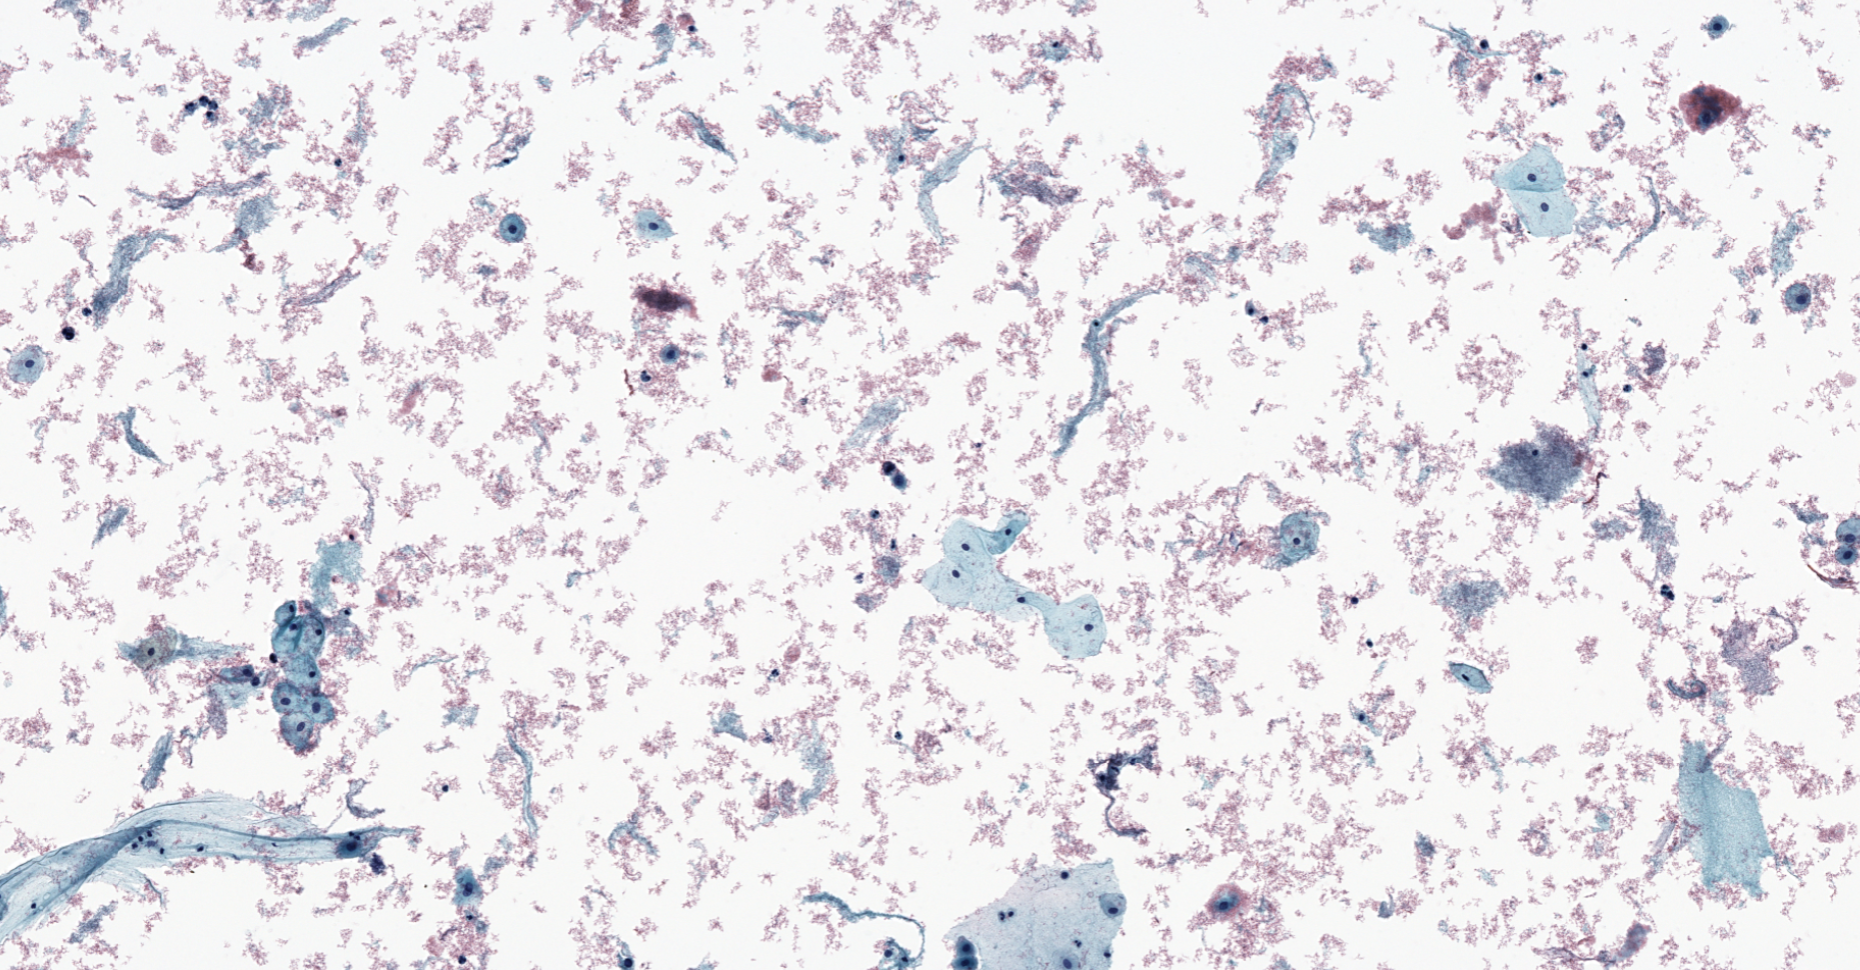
Papanicolaou-stained cervical cytology.
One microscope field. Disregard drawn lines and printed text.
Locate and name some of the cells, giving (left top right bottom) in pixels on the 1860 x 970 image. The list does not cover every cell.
- (323 817 378 867): squamous metaplasia
- (473 200 544 252): squamous metaplasia
- (644 330 708 374): squamous metaplasia
- (926 913 1010 970): basal cell(s)
- (1683 0 1759 60): squamous metaplasia
- (1775 250 1824 341): squamous metaplasia
- (1816 502 1860 587): squamous metaplasia